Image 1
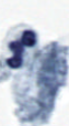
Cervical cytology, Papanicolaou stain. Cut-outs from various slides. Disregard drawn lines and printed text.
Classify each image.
Neutrophil(s).
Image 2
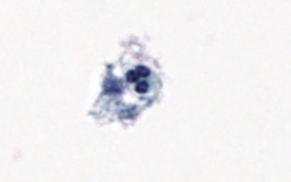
Interpretation: neutrophil(s).
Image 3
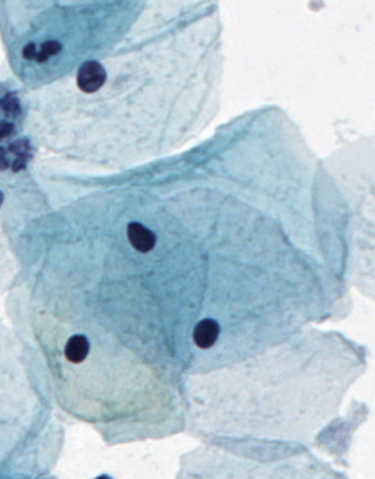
Superficial squamous cell(s). Category: normal cellular component.
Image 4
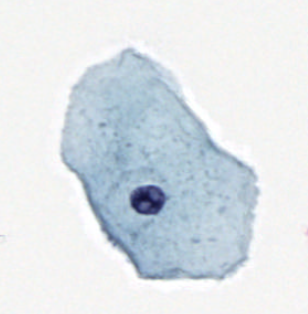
Interpretation: intermediate squamous cell(s).
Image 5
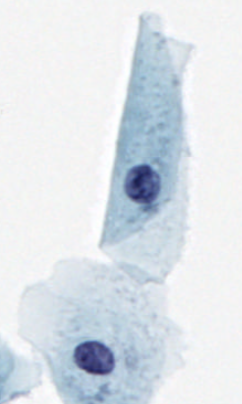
Interpretation: intermediate squamous cell(s).
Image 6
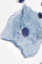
Intermediate squamous cell(s).
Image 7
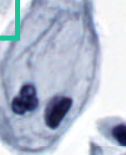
Interpretation: superficial squamous cell(s).
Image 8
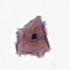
Seen here: superficial squamous cell(s) (category: normal cellular component).